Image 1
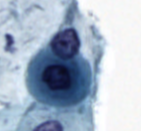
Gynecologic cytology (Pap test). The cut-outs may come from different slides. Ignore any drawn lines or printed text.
Interpretation: basal cell(s).
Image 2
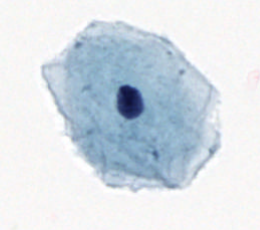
Interpretation: intermediate squamous cell(s).
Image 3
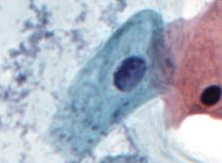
Interpretation: intermediate squamous cell(s).
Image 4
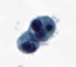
ASC-H. Category: epithelial cell abnormality, squamous.
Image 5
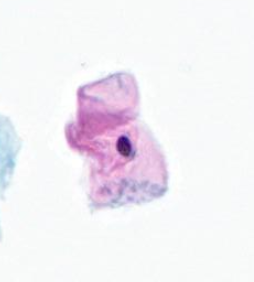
Seen here: superficial squamous cell(s) (category: normal cellular component).
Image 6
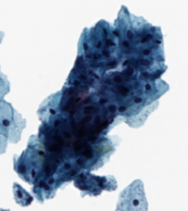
This shows intermediate squamous cell(s).
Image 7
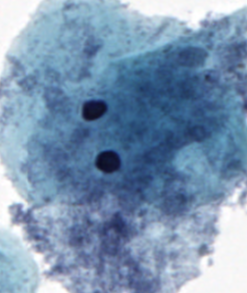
Read as shift in flora suggestive of bacterial vaginosis.
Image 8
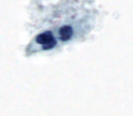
Interpretation: polymorphonuclear neutrophil(s).